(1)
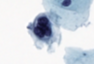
Cervical cytology, Papanicolaou stain.
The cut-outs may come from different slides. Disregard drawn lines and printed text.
Atypical squamous cells, cannot exclude HSIL (ASC-H).
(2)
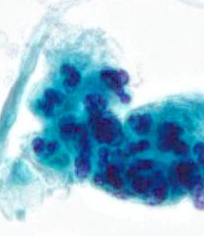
Read as polymorphonuclear neutrophil(s).